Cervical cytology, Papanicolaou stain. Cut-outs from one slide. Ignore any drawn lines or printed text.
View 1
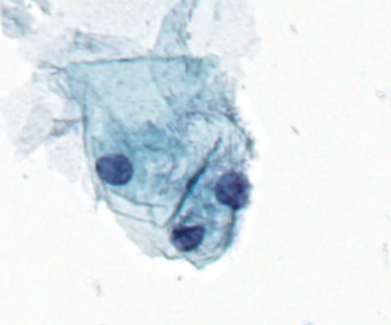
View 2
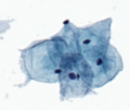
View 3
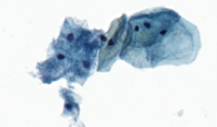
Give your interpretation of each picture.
View 1: intermediate squamous cell(s)
View 2: Gardnerella vaginalis (shift in flora suggestive of bacterial vaginosis)
View 3: Gardnerella vaginalis (shift in flora suggestive of bacterial vaginosis)